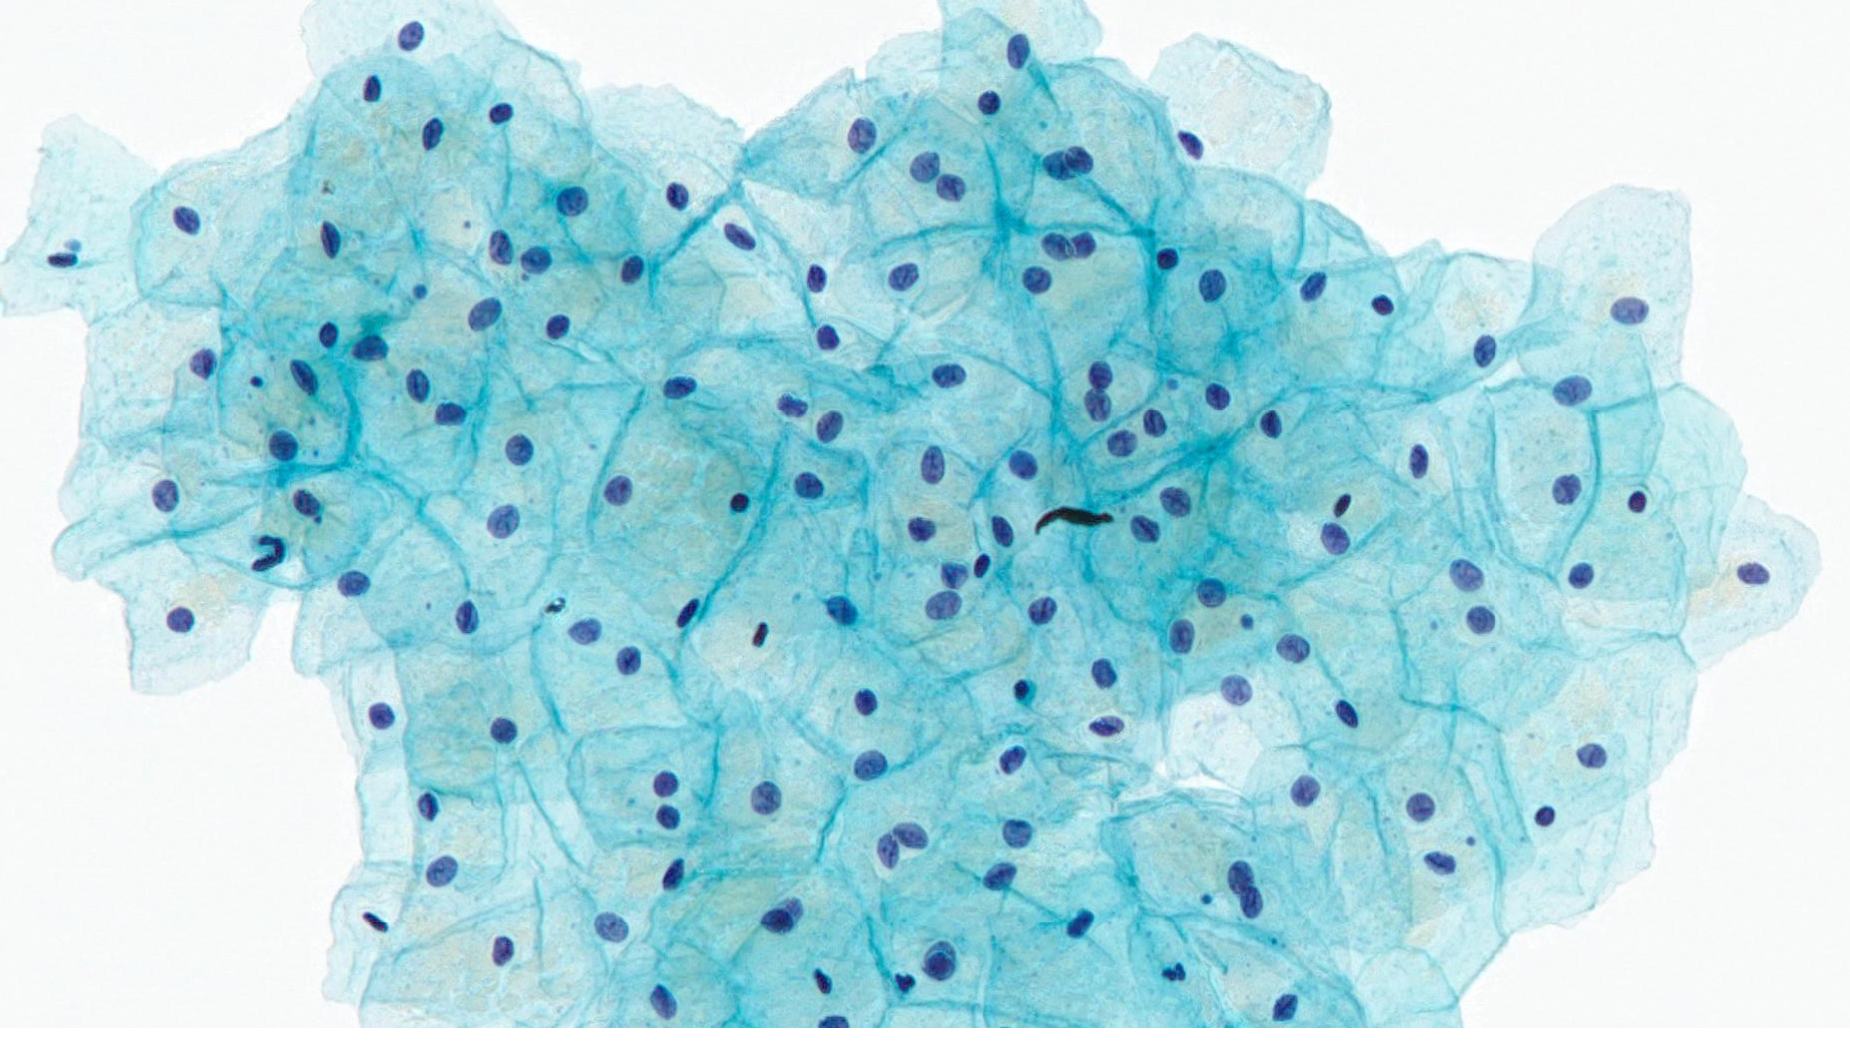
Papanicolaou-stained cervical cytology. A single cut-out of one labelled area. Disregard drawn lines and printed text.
Finding: intermediate squamous cell(s)
Category: normal cellular component